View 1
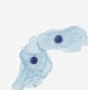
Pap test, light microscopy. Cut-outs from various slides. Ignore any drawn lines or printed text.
Finding: intermediate squamous cell(s)
Category: normal cellular component
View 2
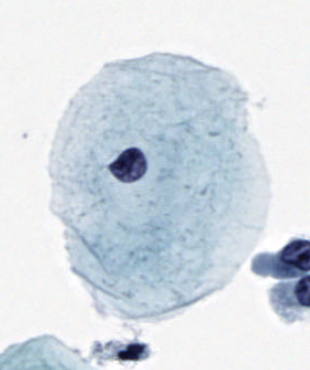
Finding: intermediate squamous cell(s)
Category: normal cellular component
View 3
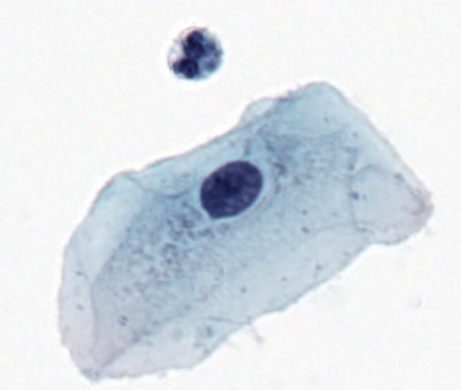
Finding: intermediate squamous cell(s)
Category: normal cellular component
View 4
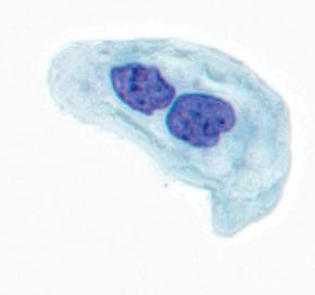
Finding: LSIL
Category: epithelial cell abnormality, squamous
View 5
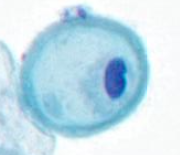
Finding: intermediate squamous cell(s)
Category: normal cellular component